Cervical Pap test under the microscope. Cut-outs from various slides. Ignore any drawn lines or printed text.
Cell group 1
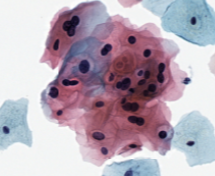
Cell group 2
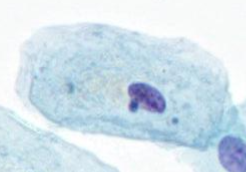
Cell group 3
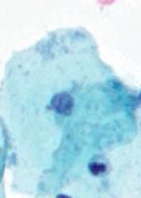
Cell group 1: atypical squamous cells of undetermined significance (ASC-US)
Cell group 2: intermediate squamous cell(s)
Cell group 3: intermediate squamous cell(s)